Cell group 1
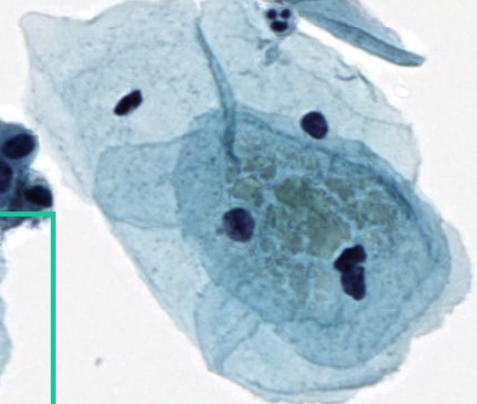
Pap test, light microscopy.
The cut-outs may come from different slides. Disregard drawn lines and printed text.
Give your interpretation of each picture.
Intermediate squamous cell(s). Category: normal cellular component.
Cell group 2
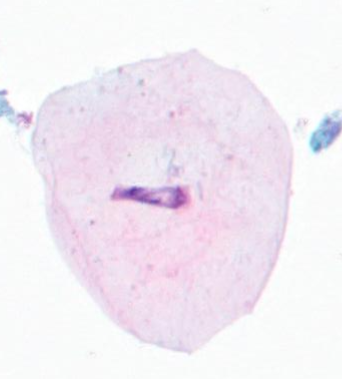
Read as superficial squamous cell(s).
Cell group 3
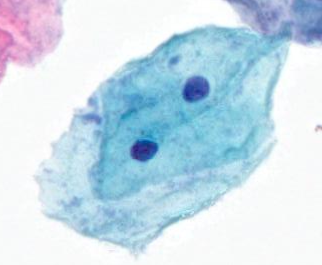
Intermediate squamous cell(s). Category: normal cellular component.
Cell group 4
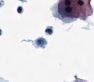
Trichomonas vaginalis. Category: organism.
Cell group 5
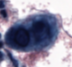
Seen here: cellular changes consistent with herpes simplex virus (category: organism).
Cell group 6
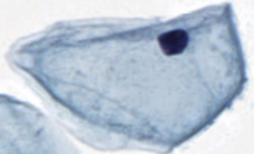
Read as superficial squamous cell(s).
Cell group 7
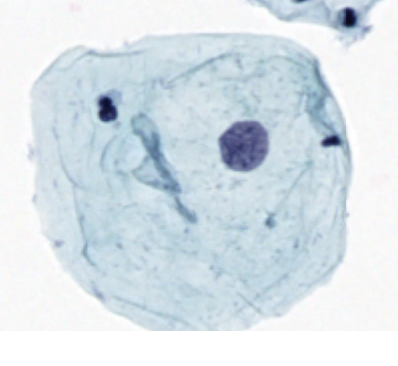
Seen here: atypical squamous cells of undetermined significance (ASC-US) (category: epithelial cell abnormality, squamous).
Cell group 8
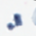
The finding here is Trichomonas vaginalis.